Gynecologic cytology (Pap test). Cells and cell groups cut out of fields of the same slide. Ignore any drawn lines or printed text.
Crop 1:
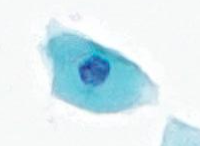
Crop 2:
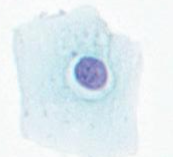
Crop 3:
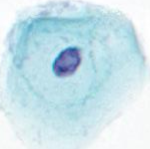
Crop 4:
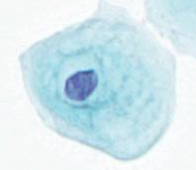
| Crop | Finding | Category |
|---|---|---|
| 1 | squamous metaplasia | non-neoplastic finding |
| 2 | squamous cell(s) with a perinuclear halo | - |
| 3 | intermediate squamous cell(s) | normal cellular component |
| 4 | intermediate squamous cell(s) | normal cellular component |